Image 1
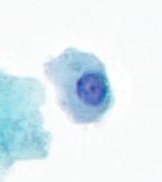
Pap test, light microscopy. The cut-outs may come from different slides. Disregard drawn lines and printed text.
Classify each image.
Seen here: parabasal cell(s) (category: normal cellular component).
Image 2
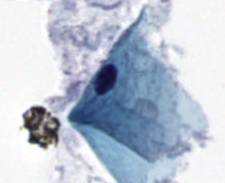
Intermediate squamous cell(s). Category: normal cellular component.
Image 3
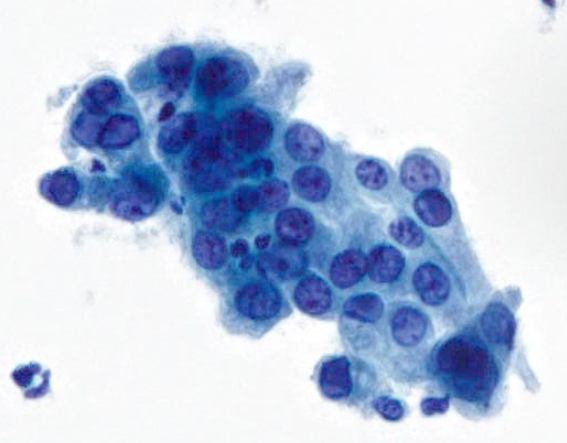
This shows endocervical cell(s).
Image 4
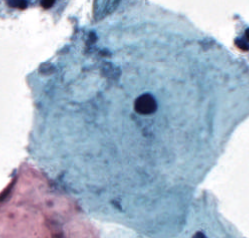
Read as superficial squamous cell(s).
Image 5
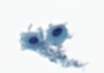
This shows squamous metaplasia.